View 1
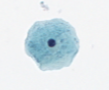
Pap test, light microscopy.
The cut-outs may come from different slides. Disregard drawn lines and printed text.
{"finding": "intermediate squamous cell(s)", "category": "normal cellular component"}
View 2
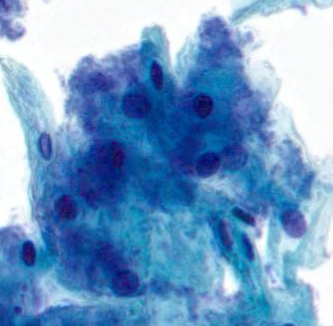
{"finding": "Gardnerella vaginalis", "category": "organism"}
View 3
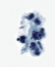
{"finding": "neutrophil(s)"}
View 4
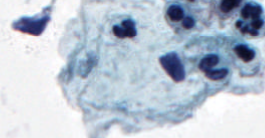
{"finding": "intermediate squamous cell(s)", "category": "normal cellular component"}
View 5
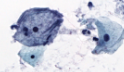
{"finding": "Gardnerella vaginalis", "category": "organism"}